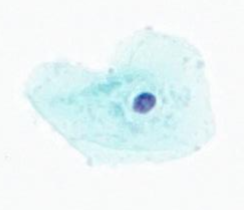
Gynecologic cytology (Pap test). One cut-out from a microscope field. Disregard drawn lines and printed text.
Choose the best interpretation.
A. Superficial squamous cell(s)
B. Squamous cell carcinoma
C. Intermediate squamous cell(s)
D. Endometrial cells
A. Superficial squamous cell(s)